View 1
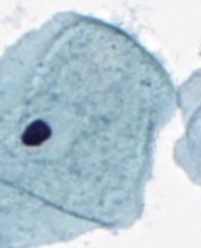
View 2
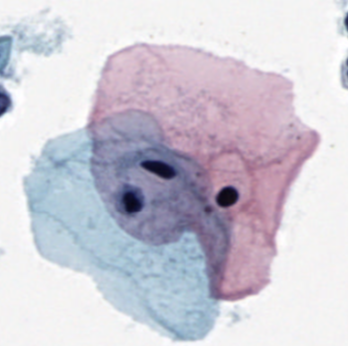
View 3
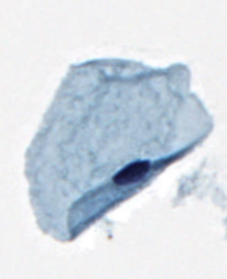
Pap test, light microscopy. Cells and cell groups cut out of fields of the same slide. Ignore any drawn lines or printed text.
View 1: superficial squamous cell(s)
View 2: superficial squamous cell(s)
View 3: superficial squamous cell(s)